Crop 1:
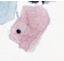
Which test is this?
Cervical cytology, Papanicolaou stain.
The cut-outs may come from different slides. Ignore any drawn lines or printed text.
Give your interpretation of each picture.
Superficial squamous cell(s).
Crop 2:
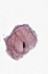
Read as superficial squamous cell(s).
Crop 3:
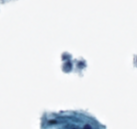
Read as Trichomonas vaginalis.
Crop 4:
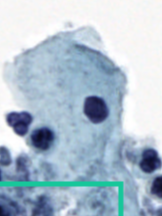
Intermediate squamous cell(s).
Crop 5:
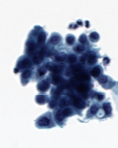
ASC-H.